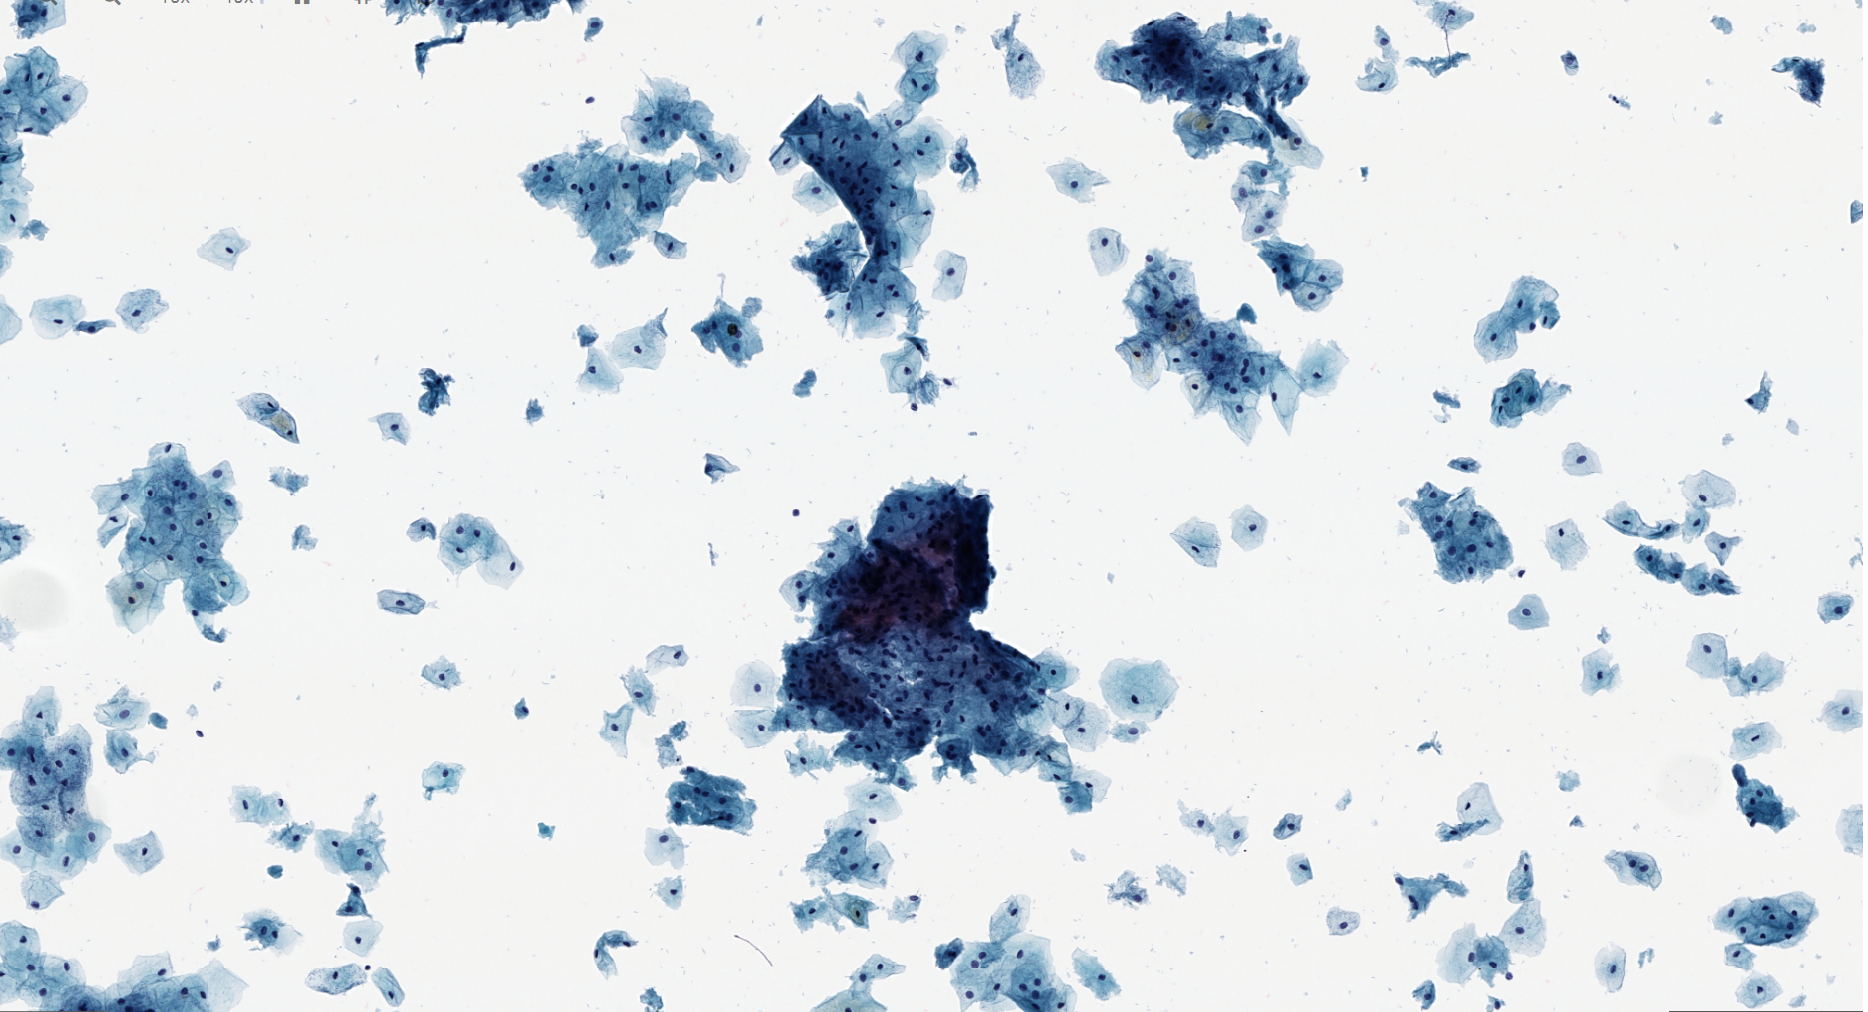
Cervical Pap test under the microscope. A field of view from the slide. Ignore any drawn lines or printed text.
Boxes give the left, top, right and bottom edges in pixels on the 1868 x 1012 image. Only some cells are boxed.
- left=713, top=907, right=787, bottom=987: Candida spp.
- left=725, top=651, right=790, bottom=765: intermediate squamous cell(s)
- left=1161, top=501, right=1281, bottom=582: superficial squamous cell(s)
- left=1419, top=0, right=1478, bottom=97: Candida spp.
- left=1779, top=69, right=1831, bottom=119: Candida spp.